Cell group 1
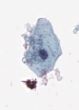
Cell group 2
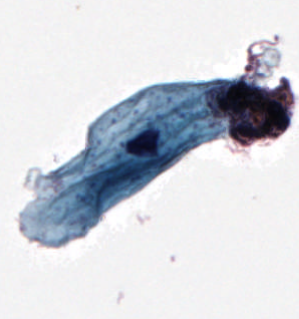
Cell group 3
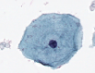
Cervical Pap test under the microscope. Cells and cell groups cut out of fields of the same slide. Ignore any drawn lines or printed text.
Cell group 1: intermediate squamous cell(s)
Cell group 2: intermediate squamous cell(s)
Cell group 3: intermediate squamous cell(s)